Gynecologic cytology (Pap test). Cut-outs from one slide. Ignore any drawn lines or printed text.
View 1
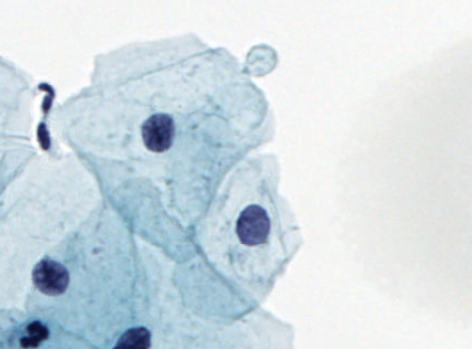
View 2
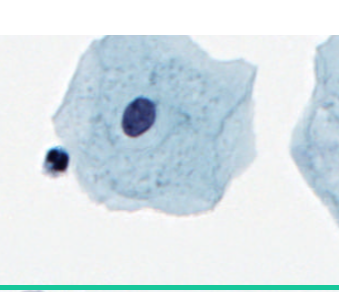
View 1: intermediate squamous cell(s)
View 2: intermediate squamous cell(s)